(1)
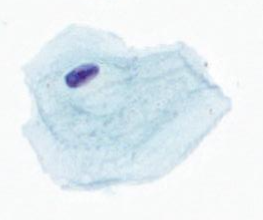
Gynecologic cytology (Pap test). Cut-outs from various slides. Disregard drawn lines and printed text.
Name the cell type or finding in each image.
Read as intermediate squamous cell(s).
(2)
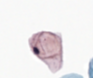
Superficial squamous cell(s). Category: normal cellular component.
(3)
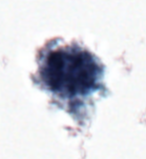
The finding here is neutrophil(s).
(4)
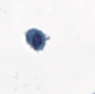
Read as squamous metaplasia.
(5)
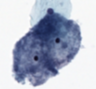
The finding here is Gardnerella vaginalis (shift in flora suggestive of bacterial vaginosis).